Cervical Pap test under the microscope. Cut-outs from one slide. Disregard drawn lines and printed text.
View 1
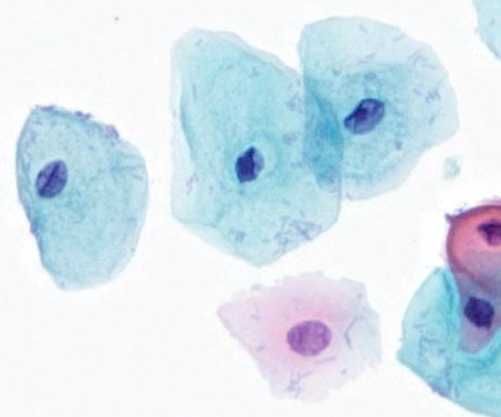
Intermediate squamous cell(s).
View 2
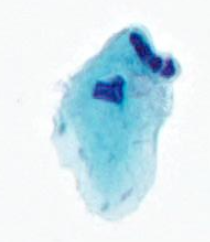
Superficial squamous cell(s).
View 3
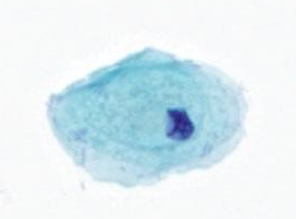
This shows superficial squamous cell(s).
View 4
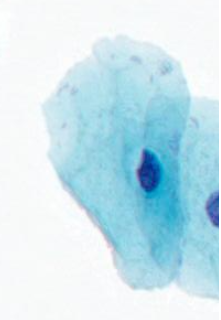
Superficial squamous cell(s). Category: normal cellular component.
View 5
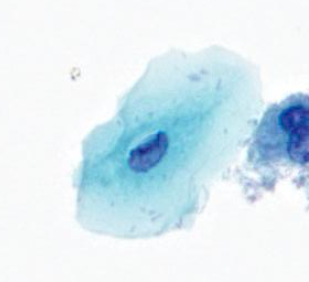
This shows intermediate squamous cell(s).
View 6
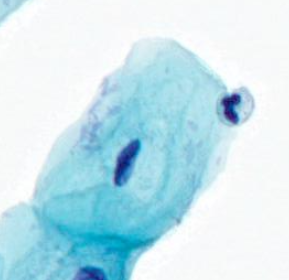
Read as superficial squamous cell(s).